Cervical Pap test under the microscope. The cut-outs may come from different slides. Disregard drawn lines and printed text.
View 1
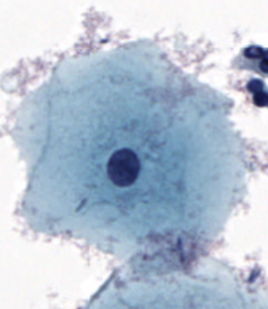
{"finding": "intermediate squamous cell(s)", "category": "normal cellular component"}
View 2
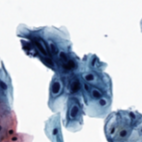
{"finding": "LSIL", "category": "epithelial cell abnormality, squamous"}
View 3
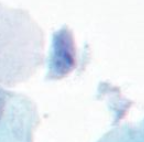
{"finding": "Trichomonas vaginalis", "category": "organism"}
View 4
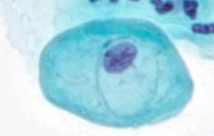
{"finding": "squamous metaplasia", "category": "non-neoplastic finding"}
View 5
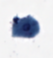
{"finding": "squamous metaplasia", "category": "non-neoplastic finding"}
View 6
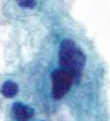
{"finding": "squamous cell carcinoma", "category": "epithelial cell abnormality, squamous"}
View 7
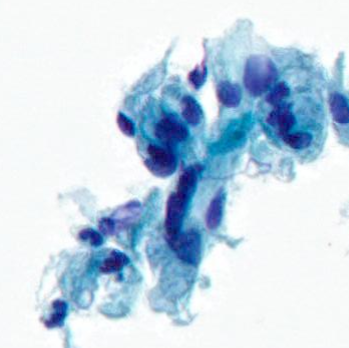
{"finding": "atypical glandular cells, favor neoplastic", "category": "epithelial cell abnormality, glandular"}
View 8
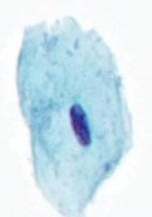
{"finding": "superficial squamous cell(s)", "category": "normal cellular component"}